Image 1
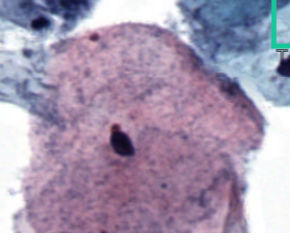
Cervical Pap test under the microscope.
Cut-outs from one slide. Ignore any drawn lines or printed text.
Seen here: superficial squamous cell(s) (category: normal cellular component).
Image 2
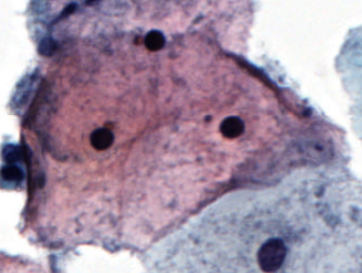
Seen here: superficial squamous cell(s) (category: normal cellular component).